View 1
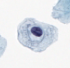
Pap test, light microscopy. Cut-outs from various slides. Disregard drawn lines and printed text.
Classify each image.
LSIL. Category: epithelial cell abnormality, squamous.
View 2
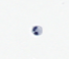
Neutrophil(s).
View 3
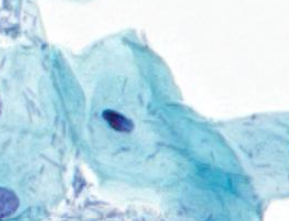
Superficial squamous cell(s). Category: normal cellular component.